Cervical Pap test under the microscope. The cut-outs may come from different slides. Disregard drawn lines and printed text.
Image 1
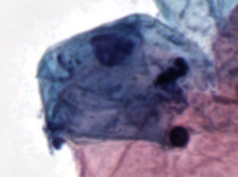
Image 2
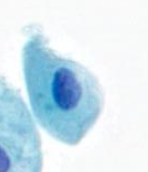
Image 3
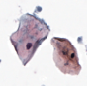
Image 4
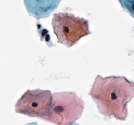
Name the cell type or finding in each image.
Image 1: intermediate squamous cell(s)
Image 2: squamous metaplasia
Image 3: superficial squamous cell(s)
Image 4: superficial squamous cell(s)